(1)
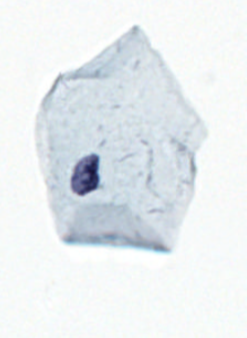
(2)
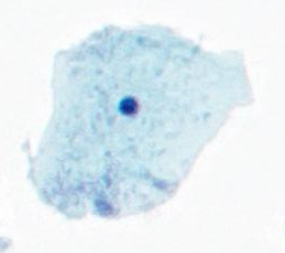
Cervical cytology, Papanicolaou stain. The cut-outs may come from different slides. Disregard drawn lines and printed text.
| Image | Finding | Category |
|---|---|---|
| 1 | intermediate squamous cell(s) | normal cellular component |
| 2 | superficial squamous cell(s) | normal cellular component |